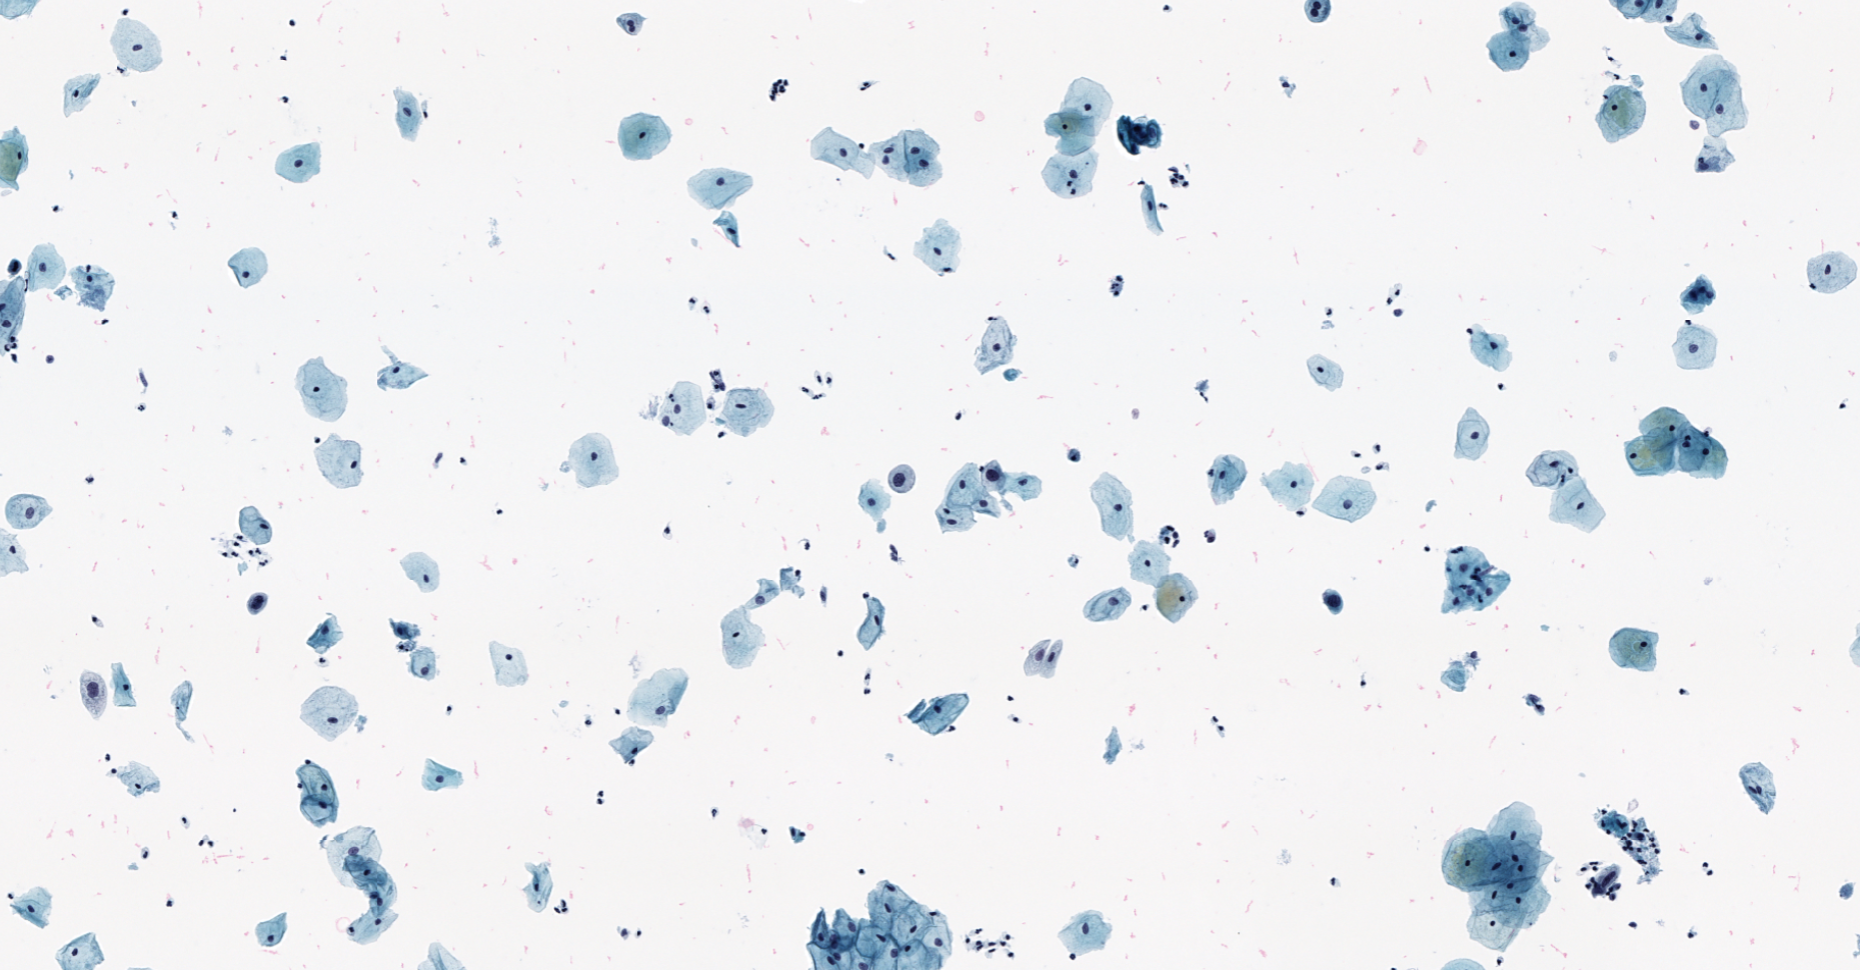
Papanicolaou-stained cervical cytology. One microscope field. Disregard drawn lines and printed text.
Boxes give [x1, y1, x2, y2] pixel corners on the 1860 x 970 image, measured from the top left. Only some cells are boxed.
ASC-H at [870, 429, 942, 506]
ASC-US at [972, 429, 1034, 501]
Pregnancy-associated change at [1130, 551, 1228, 643]
ASC-H at [1302, 574, 1360, 633]